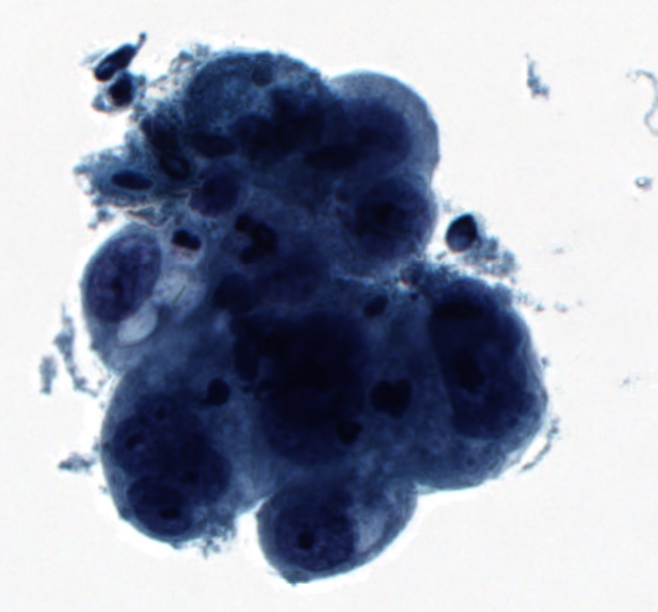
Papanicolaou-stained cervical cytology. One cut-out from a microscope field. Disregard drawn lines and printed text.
Finding: atypical endocervical cells, favor neoplastic
Category: epithelial cell abnormality, glandular